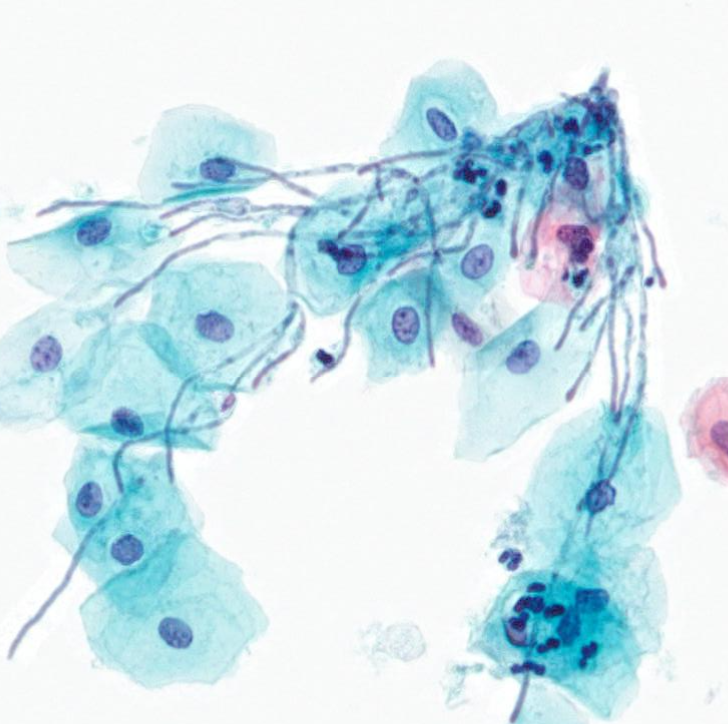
Cervical cytology, Papanicolaou stain.
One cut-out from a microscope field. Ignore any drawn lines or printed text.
Read as Candida spp.